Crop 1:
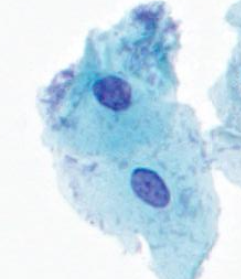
Pap test, light microscopy.
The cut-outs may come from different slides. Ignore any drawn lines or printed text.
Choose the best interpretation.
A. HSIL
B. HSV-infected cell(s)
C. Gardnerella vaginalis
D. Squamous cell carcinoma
C. Gardnerella vaginalis
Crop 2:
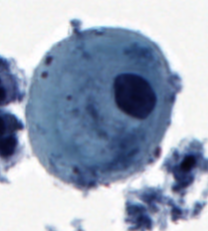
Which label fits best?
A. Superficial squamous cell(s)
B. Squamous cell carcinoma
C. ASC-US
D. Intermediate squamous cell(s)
D. Intermediate squamous cell(s)
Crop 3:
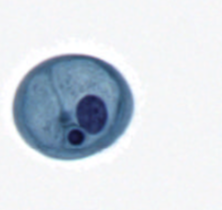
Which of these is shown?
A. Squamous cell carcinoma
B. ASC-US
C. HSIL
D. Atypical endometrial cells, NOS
B. ASC-US